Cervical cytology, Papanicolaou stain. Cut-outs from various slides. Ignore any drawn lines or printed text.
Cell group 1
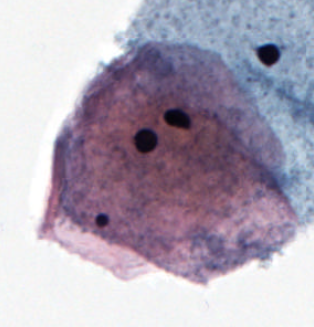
Superficial squamous cell(s). Category: normal cellular component.
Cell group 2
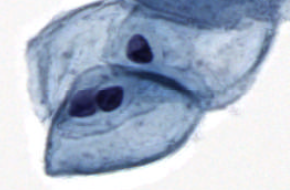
Seen here: superficial squamous cell(s) (category: normal cellular component).
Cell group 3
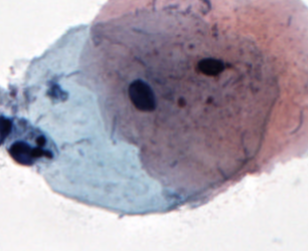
Interpretation: intermediate squamous cell(s).
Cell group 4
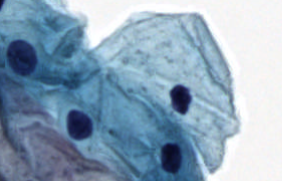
Read as intermediate squamous cell(s).
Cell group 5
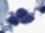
Read as cellular changes consistent with herpes simplex virus.